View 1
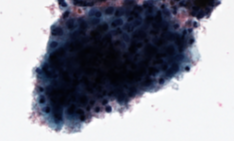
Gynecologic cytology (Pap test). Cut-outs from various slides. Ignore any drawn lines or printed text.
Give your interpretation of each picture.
Interpretation: parabasal cell(s).
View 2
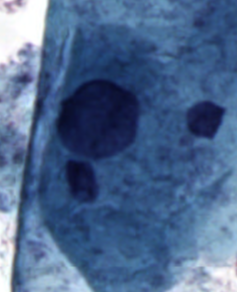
Seen here: LSIL (category: epithelial cell abnormality, squamous).
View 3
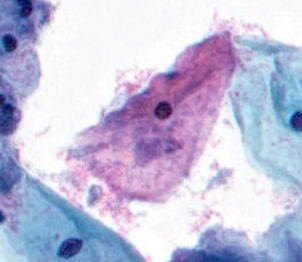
The finding here is shift in flora suggestive of bacterial vaginosis.